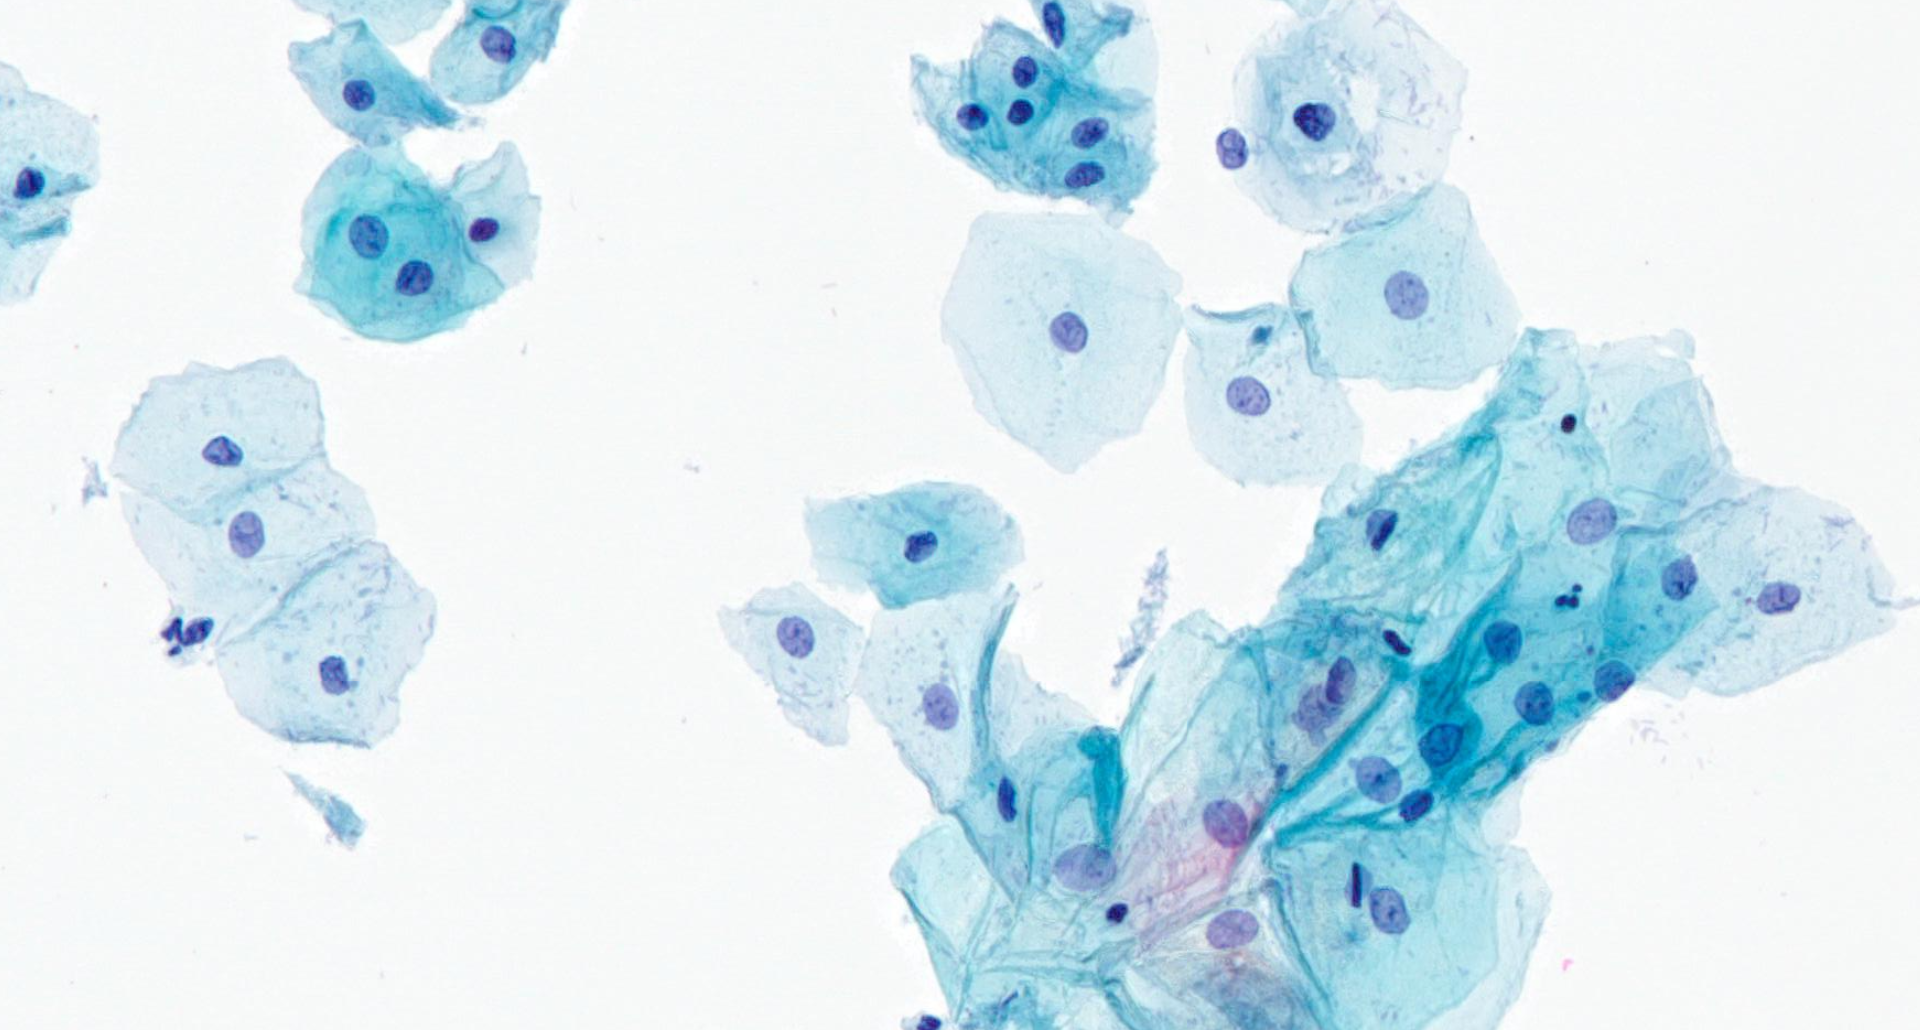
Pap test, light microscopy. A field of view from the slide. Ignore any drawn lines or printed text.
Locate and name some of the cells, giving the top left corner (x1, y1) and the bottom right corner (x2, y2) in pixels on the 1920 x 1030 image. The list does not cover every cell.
1. Intermediate squamous cell(s): x1=88, y1=363, x2=440, y2=776
2. Intermediate squamous cell(s): x1=277, y1=20, x2=571, y2=342
3. Intermediate squamous cell(s): x1=663, y1=309, x2=1890, y2=1028
4. Intermediate squamous cell(s): x1=905, y1=2, x2=1169, y2=221
5. Intermediate squamous cell(s): x1=932, y1=196, x2=1193, y2=478
6. Intermediate squamous cell(s): x1=1220, y1=0, x2=1475, y2=252